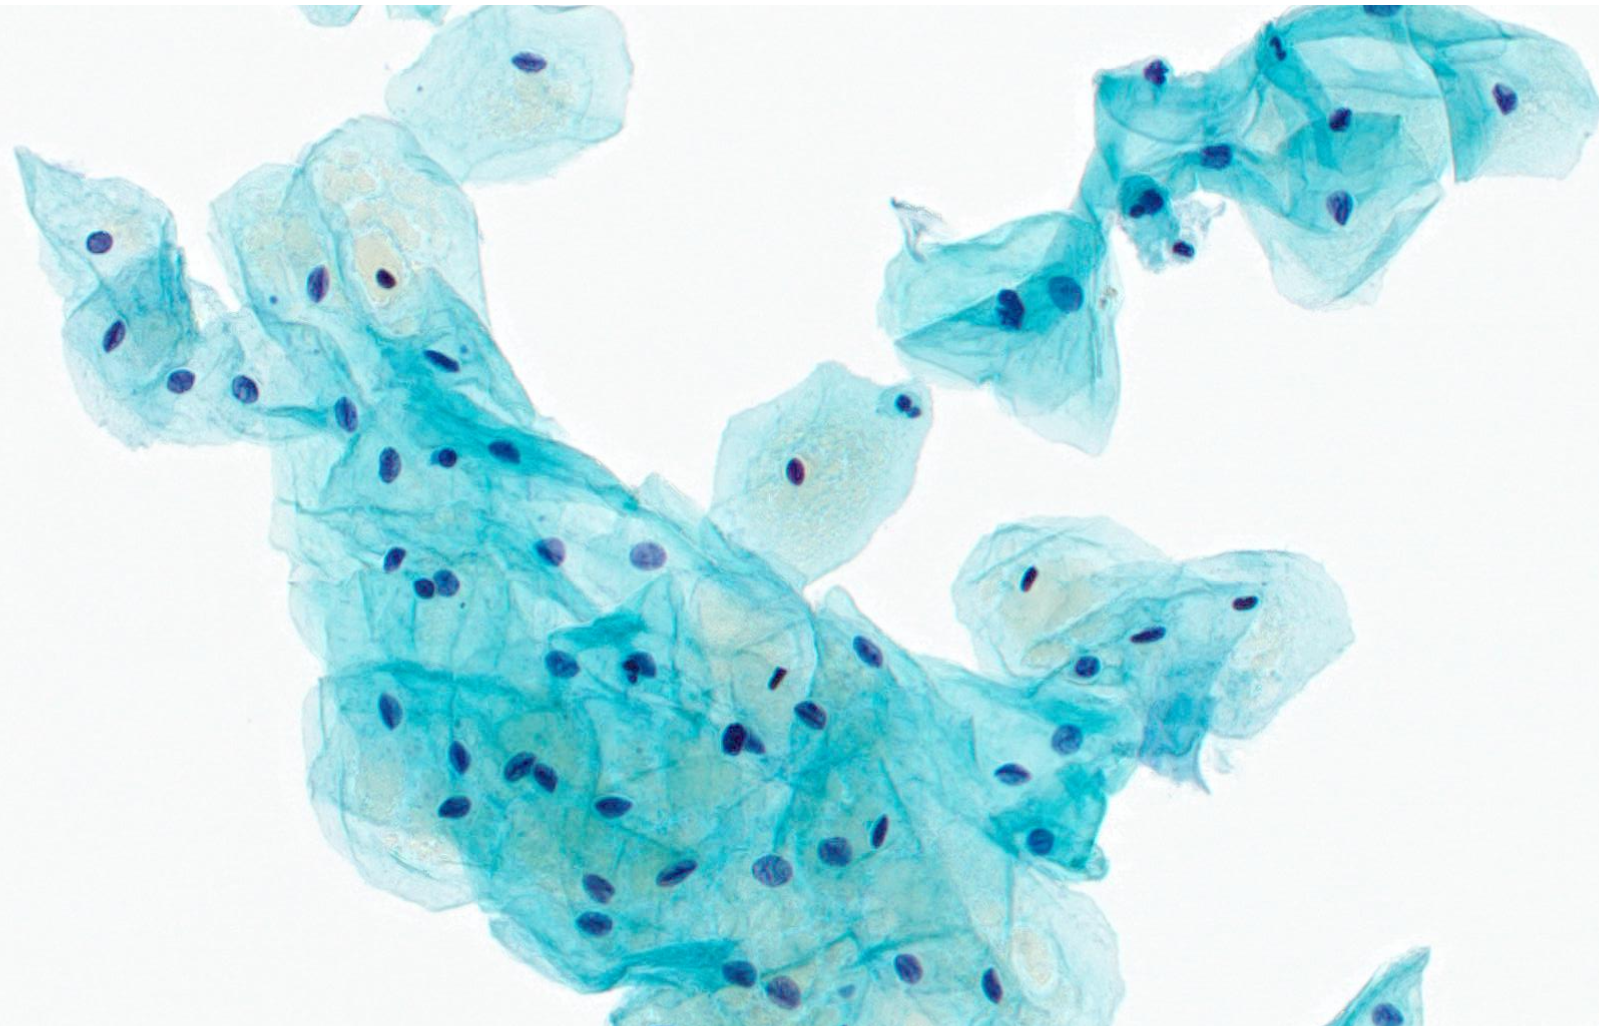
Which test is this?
Cervical Pap test under the microscope.
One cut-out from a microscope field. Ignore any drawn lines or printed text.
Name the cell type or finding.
Seen here: intermediate squamous cell(s) (category: normal cellular component).